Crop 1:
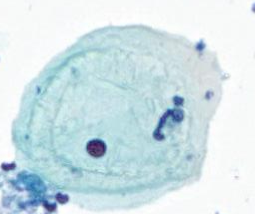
Pap test, light microscopy.
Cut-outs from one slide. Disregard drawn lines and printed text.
The finding here is superficial squamous cell(s).
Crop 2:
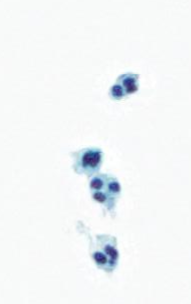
Read as neutrophil(s).
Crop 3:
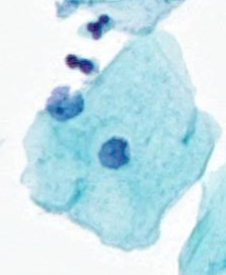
Read as intermediate squamous cell(s).
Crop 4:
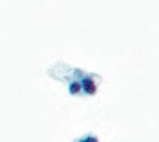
Interpretation: neutrophil(s).
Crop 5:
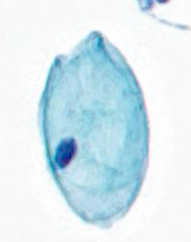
Read as intermediate squamous cell(s).
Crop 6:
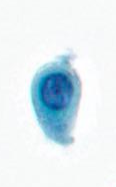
Squamous metaplasia.